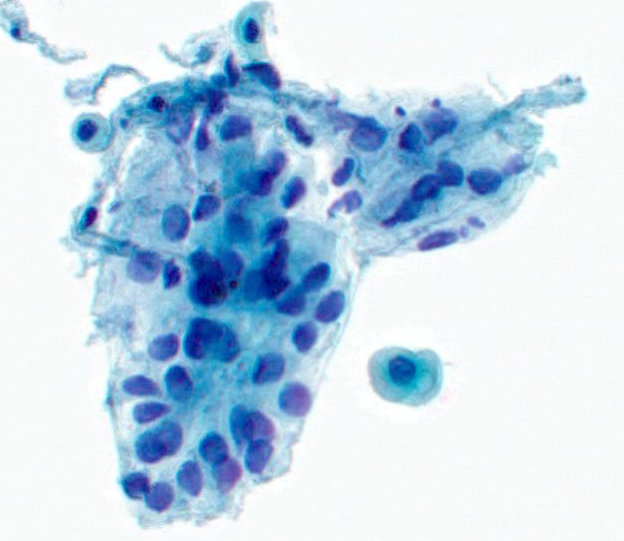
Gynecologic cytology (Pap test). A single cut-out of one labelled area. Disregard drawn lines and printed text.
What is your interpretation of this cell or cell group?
Read as parabasal cell(s).